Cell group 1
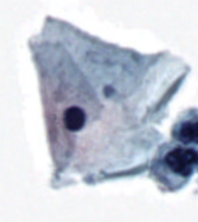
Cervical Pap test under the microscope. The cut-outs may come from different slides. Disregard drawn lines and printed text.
Finding: superficial squamous cell(s)
Category: normal cellular component
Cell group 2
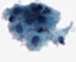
Finding: parabasal cell(s)
Category: normal cellular component
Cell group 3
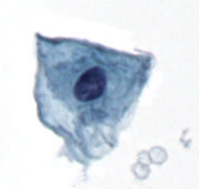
Finding: intermediate squamous cell(s)
Category: normal cellular component
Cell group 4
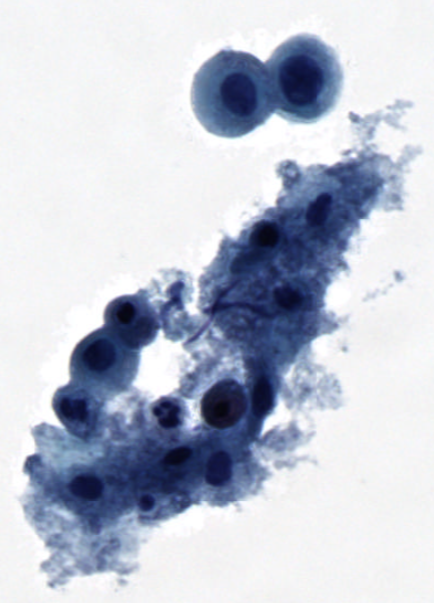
Finding: parabasal cell(s)
Category: normal cellular component
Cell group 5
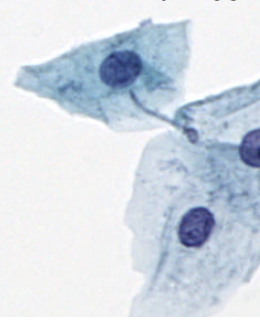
Finding: fungal organisms morphologically consistent with Candida spp.
Category: organism
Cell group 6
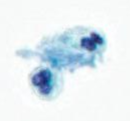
Finding: polymorphonuclear neutrophil(s)